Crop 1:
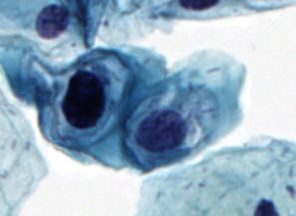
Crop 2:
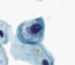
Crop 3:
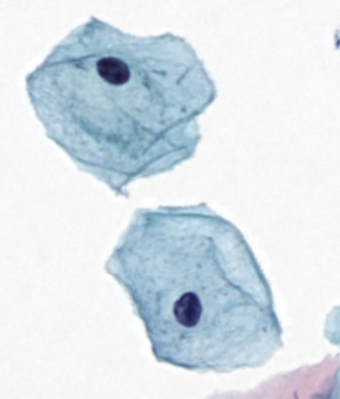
Pap test, light microscopy.
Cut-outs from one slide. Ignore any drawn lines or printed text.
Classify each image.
Crop 1: LSIL
Crop 2: LSIL
Crop 3: intermediate squamous cell(s)